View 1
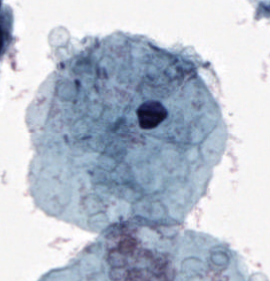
Gynecologic cytology (Pap test).
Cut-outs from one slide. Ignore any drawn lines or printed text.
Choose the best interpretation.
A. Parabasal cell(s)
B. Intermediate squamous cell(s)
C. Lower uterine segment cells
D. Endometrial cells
B. Intermediate squamous cell(s)
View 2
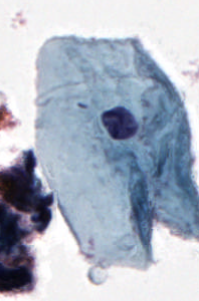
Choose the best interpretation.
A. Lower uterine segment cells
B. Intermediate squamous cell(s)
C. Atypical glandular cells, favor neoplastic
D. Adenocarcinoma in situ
B. Intermediate squamous cell(s)